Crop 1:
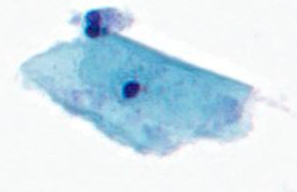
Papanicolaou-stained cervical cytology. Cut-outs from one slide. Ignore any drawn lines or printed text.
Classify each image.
Superficial squamous cell(s).
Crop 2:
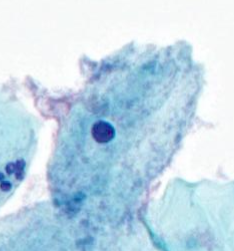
Shift in flora suggestive of bacterial vaginosis. Category: organism.
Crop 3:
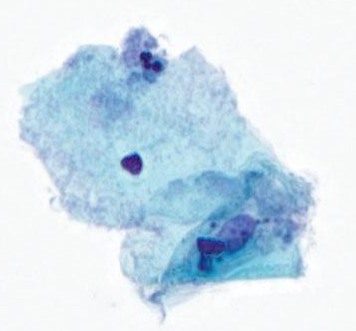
Shift in flora suggestive of bacterial vaginosis. Category: organism.
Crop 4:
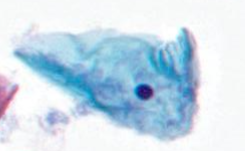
Seen here: superficial squamous cell(s) (category: normal cellular component).